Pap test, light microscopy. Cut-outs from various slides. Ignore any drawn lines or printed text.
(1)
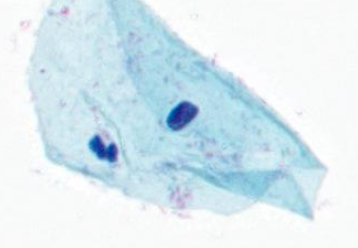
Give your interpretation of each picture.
Superficial squamous cell(s). Category: normal cellular component.
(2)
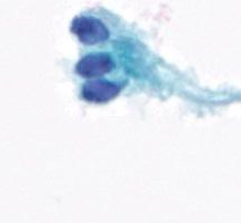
The finding here is endocervical cell(s).
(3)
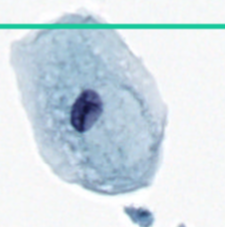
Interpretation: intermediate squamous cell(s).
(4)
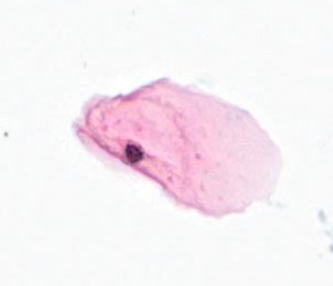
Superficial squamous cell(s). Category: normal cellular component.
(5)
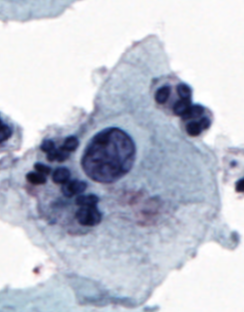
The finding here is low-grade squamous intraepithelial lesion (LSIL).